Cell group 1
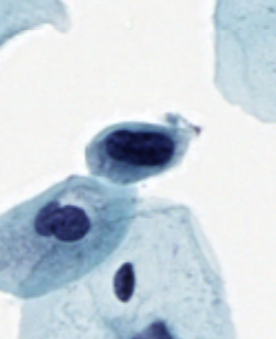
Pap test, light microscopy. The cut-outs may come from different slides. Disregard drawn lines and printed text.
Atypical squamous cells, cannot exclude HSIL (ASC-H).
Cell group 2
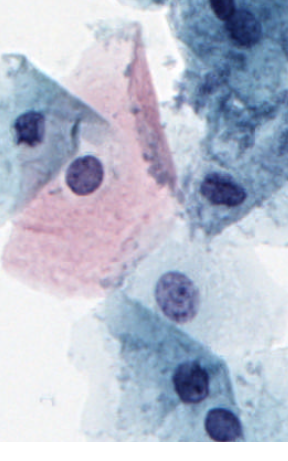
Read as intermediate squamous cell(s).
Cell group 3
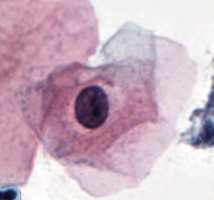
Read as superficial squamous cell(s).
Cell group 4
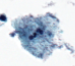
Interpretation: Gardnerella vaginalis (shift in flora suggestive of bacterial vaginosis).
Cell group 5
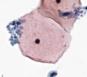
The finding here is superficial squamous cell(s).